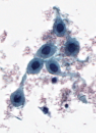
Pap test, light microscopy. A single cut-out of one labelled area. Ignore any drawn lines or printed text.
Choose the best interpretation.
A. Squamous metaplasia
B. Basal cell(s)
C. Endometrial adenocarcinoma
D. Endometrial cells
A. Squamous metaplasia